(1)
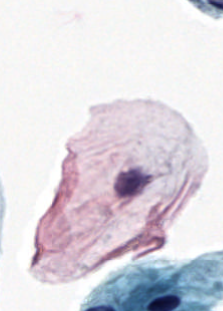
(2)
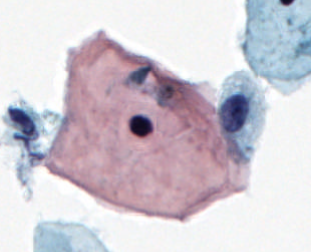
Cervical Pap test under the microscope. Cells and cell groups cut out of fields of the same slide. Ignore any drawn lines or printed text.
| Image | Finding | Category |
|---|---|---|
| 1 | superficial squamous cell(s) | normal cellular component |
| 2 | superficial squamous cell(s) | normal cellular component |